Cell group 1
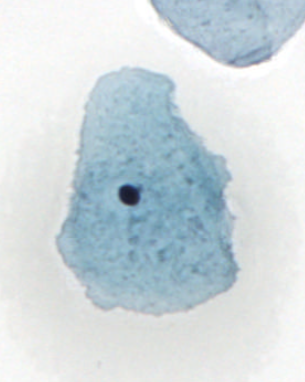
Papanicolaou-stained cervical cytology.
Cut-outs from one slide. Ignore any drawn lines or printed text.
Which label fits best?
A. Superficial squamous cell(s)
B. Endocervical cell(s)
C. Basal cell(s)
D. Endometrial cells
A. Superficial squamous cell(s)
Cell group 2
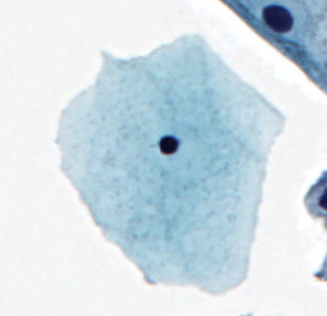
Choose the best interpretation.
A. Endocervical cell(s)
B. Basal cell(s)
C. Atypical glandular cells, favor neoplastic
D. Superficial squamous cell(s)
D. Superficial squamous cell(s)
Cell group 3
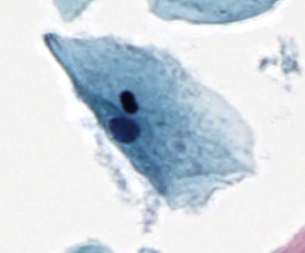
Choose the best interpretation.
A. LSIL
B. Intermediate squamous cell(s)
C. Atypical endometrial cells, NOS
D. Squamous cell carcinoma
B. Intermediate squamous cell(s)